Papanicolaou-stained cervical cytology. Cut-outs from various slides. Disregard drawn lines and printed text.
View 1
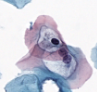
Seen here: low-grade squamous intraepithelial lesion (LSIL) (category: epithelial cell abnormality, squamous).
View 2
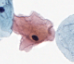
Read as superficial squamous cell(s).
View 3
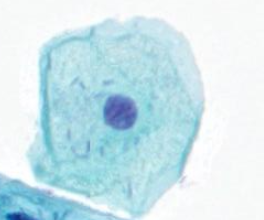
Read as intermediate squamous cell(s).
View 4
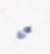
This shows Trichomonas vaginalis.
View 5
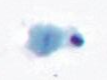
Interpretation: Trichomonas vaginalis.